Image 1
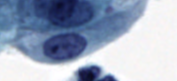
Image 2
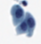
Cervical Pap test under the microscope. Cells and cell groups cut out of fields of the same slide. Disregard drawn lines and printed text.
Image 1: squamous metaplasia
Image 2: squamous metaplasia